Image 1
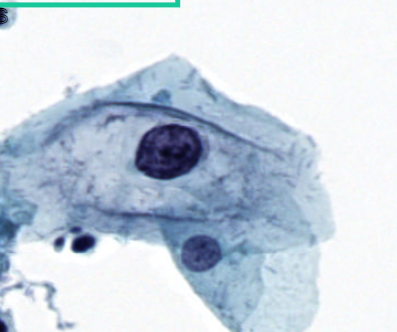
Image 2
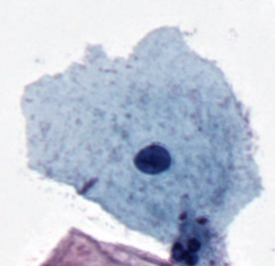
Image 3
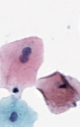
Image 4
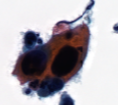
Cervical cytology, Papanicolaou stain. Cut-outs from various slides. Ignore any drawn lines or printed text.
Image 1: ASC-US
Image 2: intermediate squamous cell(s)
Image 3: superficial squamous cell(s)
Image 4: HSIL